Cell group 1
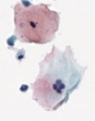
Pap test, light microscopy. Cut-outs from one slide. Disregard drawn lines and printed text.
Seen here: superficial squamous cell(s) (category: normal cellular component).
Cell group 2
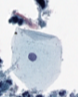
Read as intermediate squamous cell(s).
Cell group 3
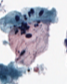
Seen here: superficial squamous cell(s) (category: normal cellular component).